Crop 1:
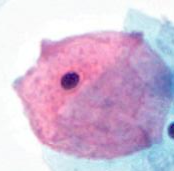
Cervical Pap test under the microscope.
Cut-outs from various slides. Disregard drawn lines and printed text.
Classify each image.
This shows superficial squamous cell(s).
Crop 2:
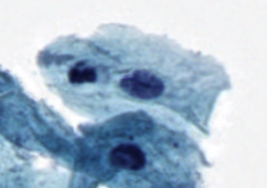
Read as intermediate squamous cell(s).
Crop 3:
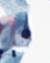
Low-grade squamous intraepithelial lesion (LSIL).